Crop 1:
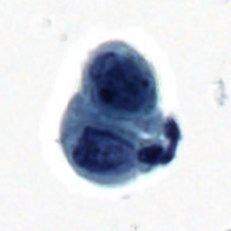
Gynecologic cytology (Pap test).
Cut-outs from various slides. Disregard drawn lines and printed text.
High-grade squamous intraepithelial lesion (HSIL).
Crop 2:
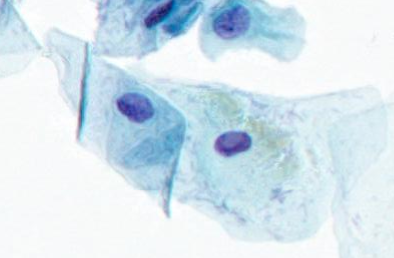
LSIL.
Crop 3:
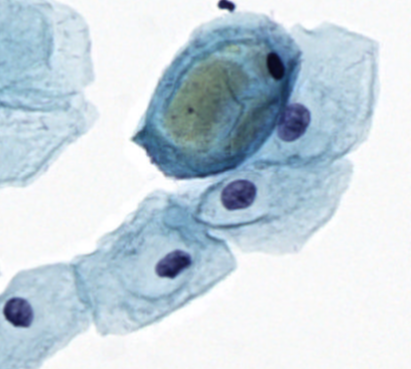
Read as intermediate squamous cell(s).
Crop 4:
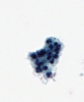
Polymorphonuclear neutrophil(s).
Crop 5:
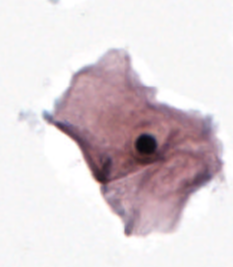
Interpretation: superficial squamous cell(s).
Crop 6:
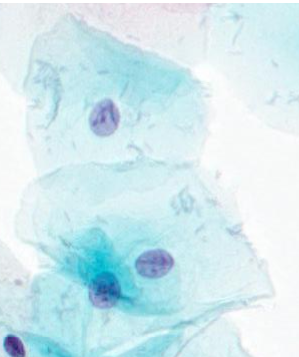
Intermediate squamous cell(s). Category: normal cellular component.